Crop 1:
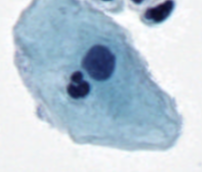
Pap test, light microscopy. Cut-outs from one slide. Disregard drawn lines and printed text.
Finding: intermediate squamous cell(s)
Category: normal cellular component
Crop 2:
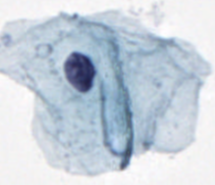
Finding: intermediate squamous cell(s)
Category: normal cellular component
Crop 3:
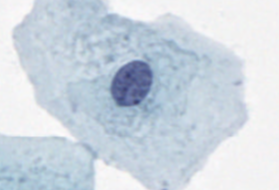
Finding: intermediate squamous cell(s)
Category: normal cellular component